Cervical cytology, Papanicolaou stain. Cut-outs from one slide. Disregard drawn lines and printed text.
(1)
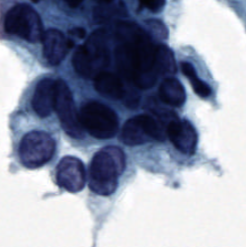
Finding: HSIL
Category: epithelial cell abnormality, squamous
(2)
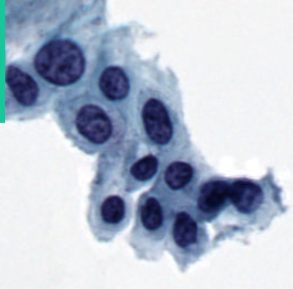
Finding: HSIL
Category: epithelial cell abnormality, squamous
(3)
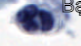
Finding: polymorphonuclear neutrophil(s)
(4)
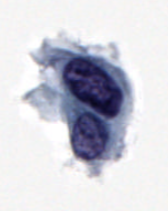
Finding: HSIL
Category: epithelial cell abnormality, squamous
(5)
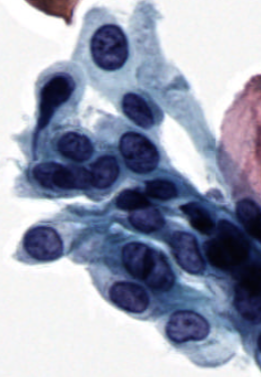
Finding: HSIL
Category: epithelial cell abnormality, squamous